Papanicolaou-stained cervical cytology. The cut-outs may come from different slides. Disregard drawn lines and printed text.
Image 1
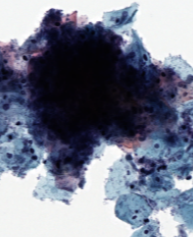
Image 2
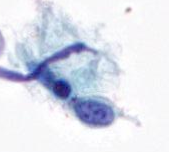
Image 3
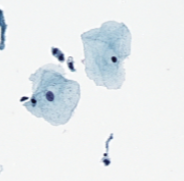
Image 1: Gardnerella vaginalis
Image 2: high-grade squamous intraepithelial lesion (HSIL)
Image 3: intermediate squamous cell(s)